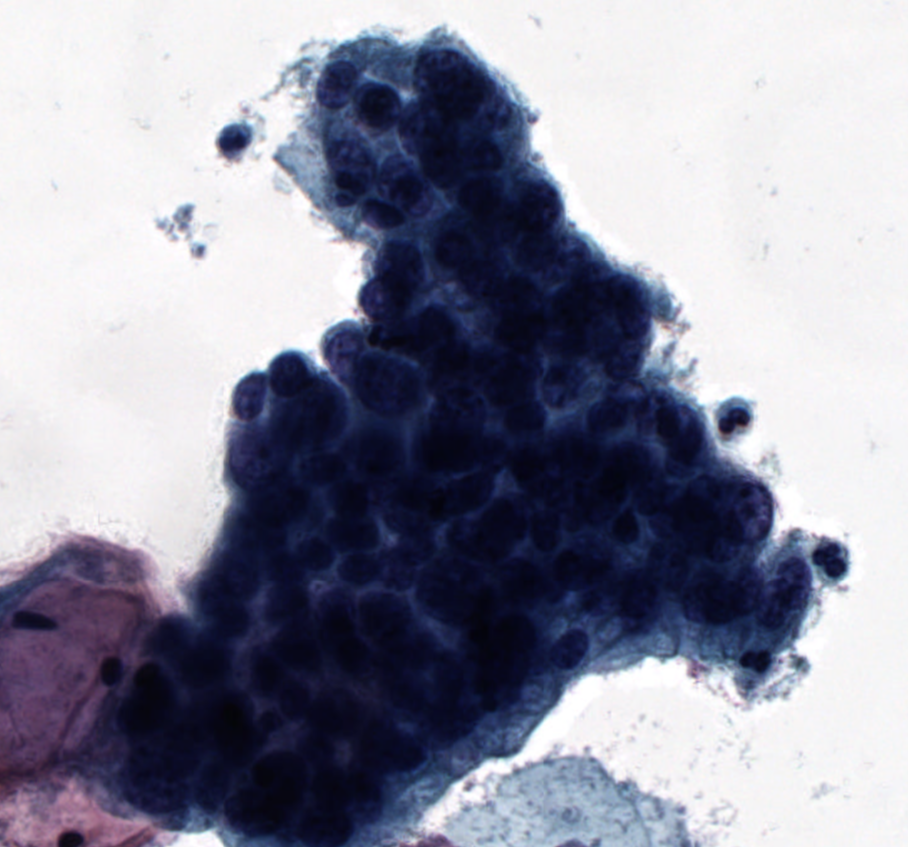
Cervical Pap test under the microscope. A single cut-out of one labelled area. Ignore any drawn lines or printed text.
Finding: atypical endocervical cells, NOS
Category: epithelial cell abnormality, glandular